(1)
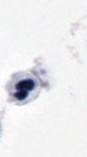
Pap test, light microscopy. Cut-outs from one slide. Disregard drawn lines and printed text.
Polymorphonuclear neutrophil(s).
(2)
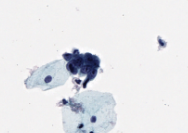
Adenocarcinoma in situ (AIS). Category: epithelial cell abnormality, glandular.
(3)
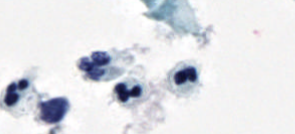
Read as polymorphonuclear neutrophil(s).
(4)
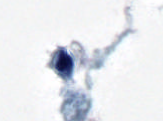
The finding here is polymorphonuclear neutrophil(s).
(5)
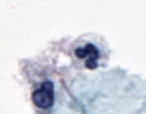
This shows polymorphonuclear neutrophil(s).
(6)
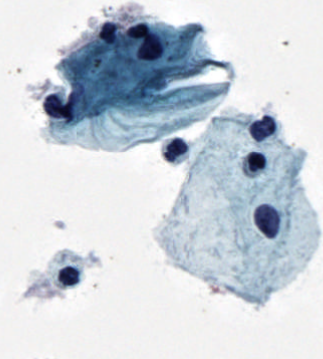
Intermediate squamous cell(s). Category: normal cellular component.